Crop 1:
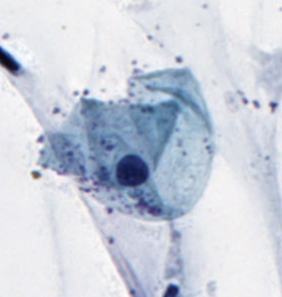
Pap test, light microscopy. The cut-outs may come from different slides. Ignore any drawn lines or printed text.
Interpretation: intermediate squamous cell(s).
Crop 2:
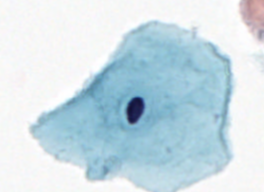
The finding here is superficial squamous cell(s).
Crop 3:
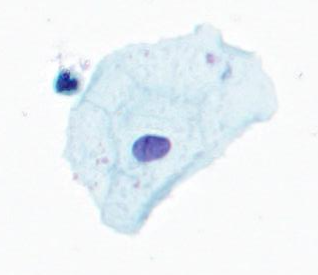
The finding here is intermediate squamous cell(s).